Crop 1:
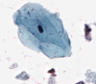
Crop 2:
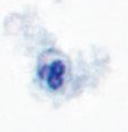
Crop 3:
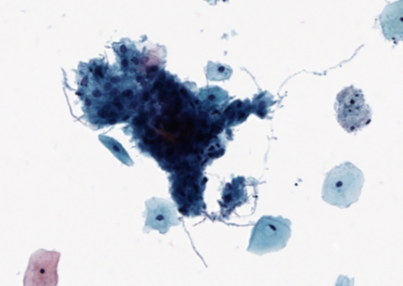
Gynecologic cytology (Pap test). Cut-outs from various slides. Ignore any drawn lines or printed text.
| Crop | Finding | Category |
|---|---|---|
| 1 | intermediate squamous cell(s) | normal cellular component |
| 2 | neutrophil(s) | - |
| 3 | fungal organisms morphologically consistent with Candida spp. | organism |